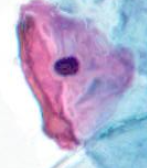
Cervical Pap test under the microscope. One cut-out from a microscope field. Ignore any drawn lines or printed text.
{"finding": "superficial squamous cell(s)", "category": "normal cellular component"}